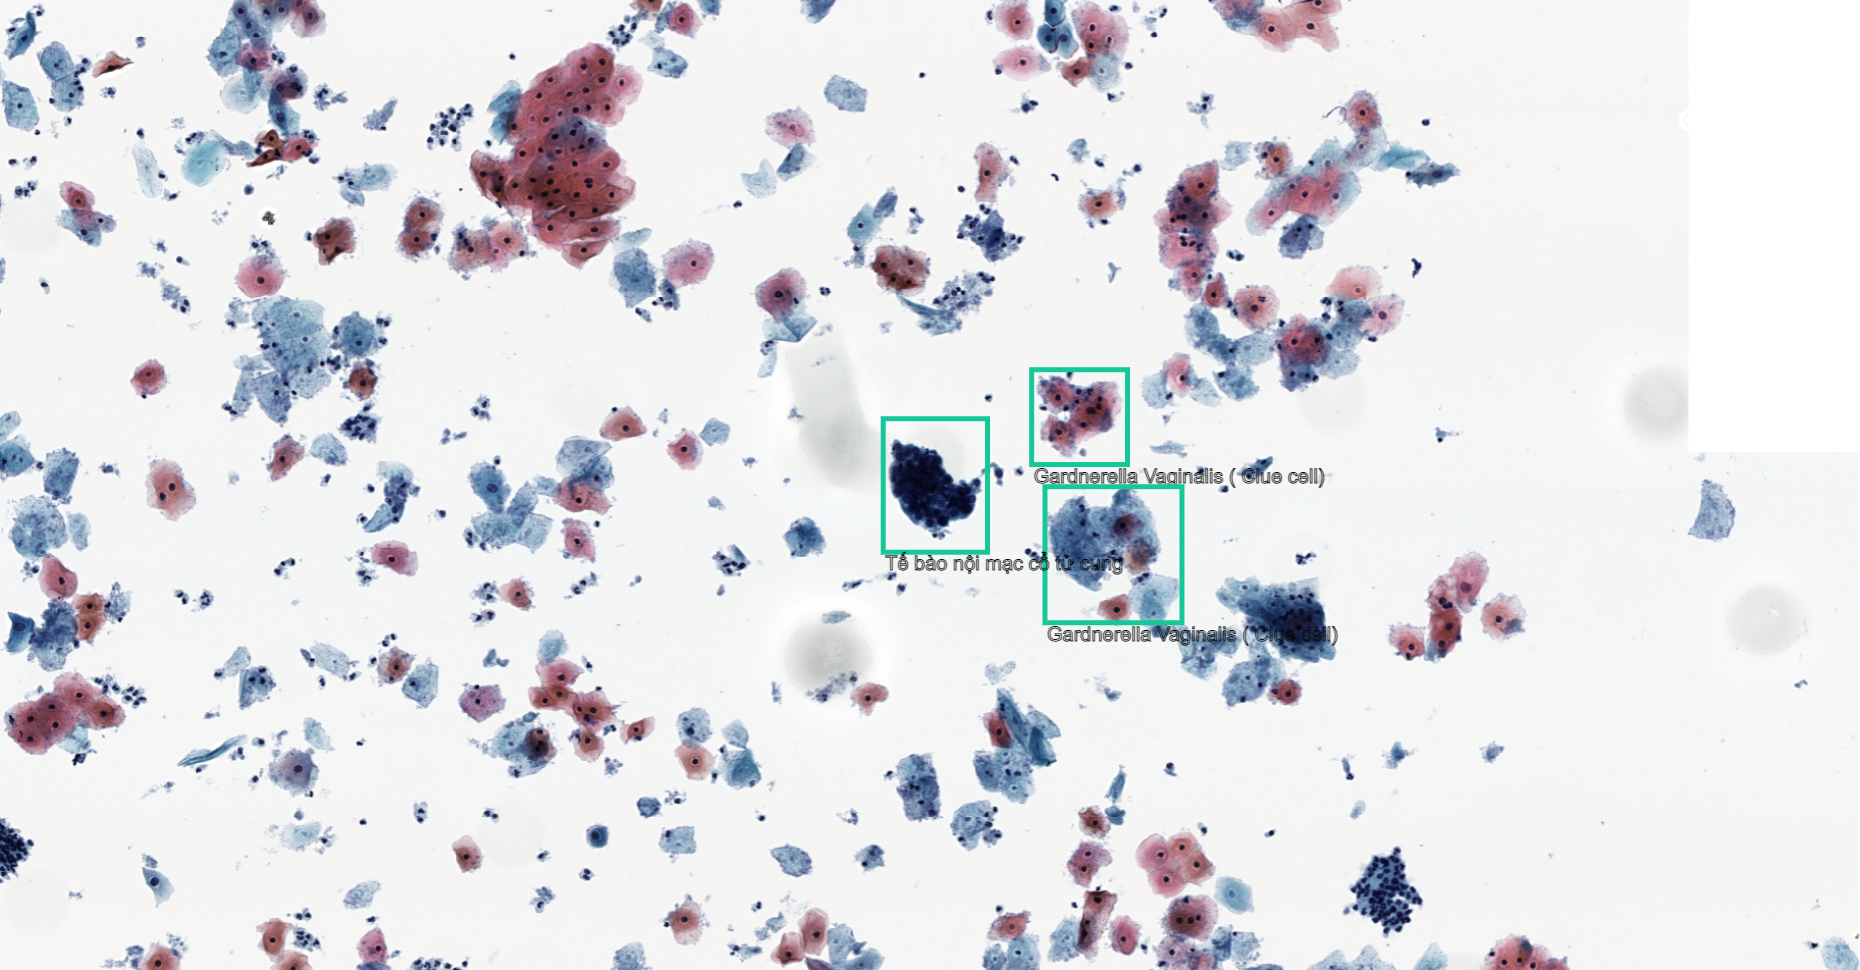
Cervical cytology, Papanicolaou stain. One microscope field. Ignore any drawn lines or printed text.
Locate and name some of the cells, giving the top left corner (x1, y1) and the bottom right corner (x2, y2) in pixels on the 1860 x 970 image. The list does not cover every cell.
- x1=136, y1=860, x2=189, y2=909: intermediate squamous cell(s)
- x1=265, y1=747, x2=338, y2=807: Gardnerella vaginalis (shift in flora suggestive of bacterial vaginosis)
- x1=1032, y1=370, x2=1128, y2=465: Gardnerella vaginalis (shift in flora suggestive of bacterial vaginosis)
- x1=1045, y1=487, x2=1182, y2=623: Gardnerella vaginalis (shift in flora suggestive of bacterial vaginosis)